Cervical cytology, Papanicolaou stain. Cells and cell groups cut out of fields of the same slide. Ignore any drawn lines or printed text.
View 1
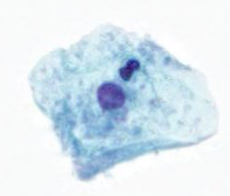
Finding: intermediate squamous cell(s)
Category: normal cellular component
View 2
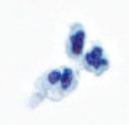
Finding: polymorphonuclear neutrophil(s)